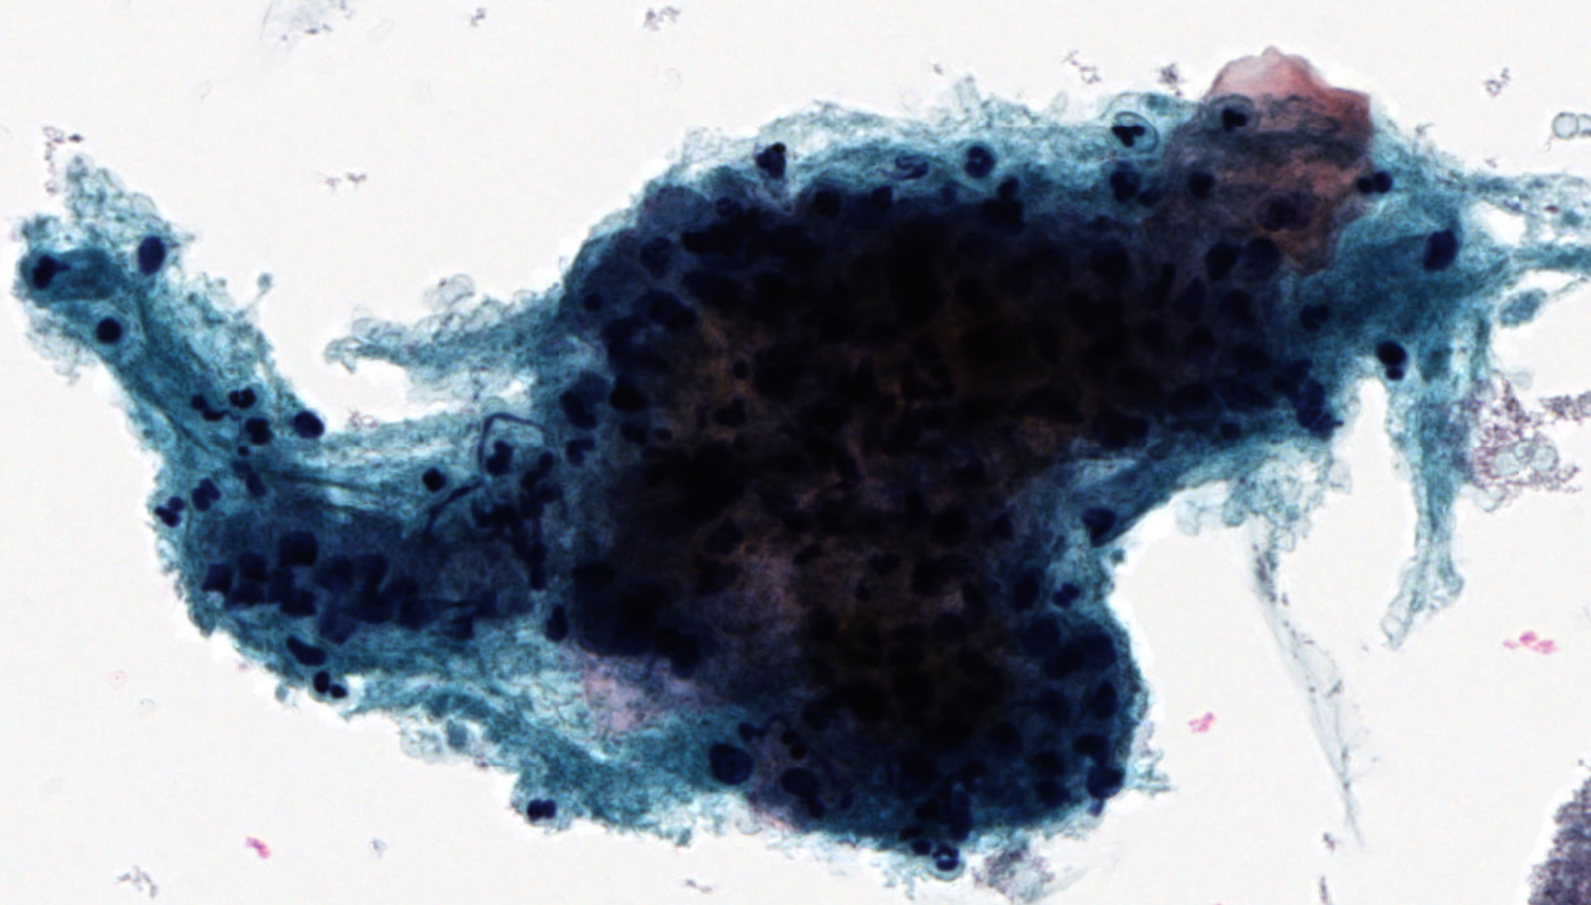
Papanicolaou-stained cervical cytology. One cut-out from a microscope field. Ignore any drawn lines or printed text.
Finding: neutrophil(s)